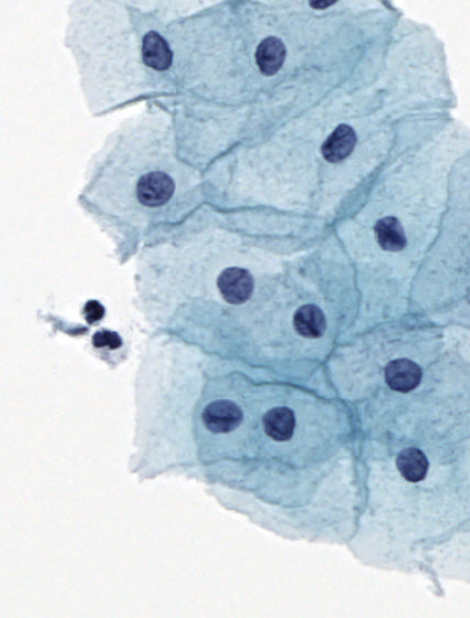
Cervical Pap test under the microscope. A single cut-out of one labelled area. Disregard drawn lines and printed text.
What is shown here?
The finding here is intermediate squamous cell(s).